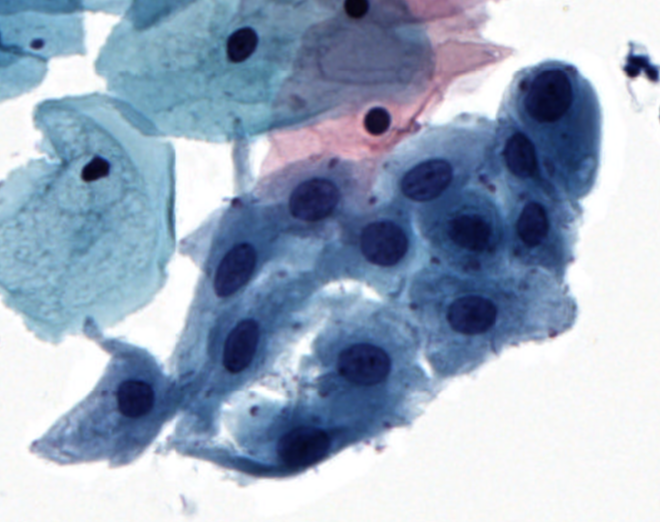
Pap test, light microscopy.
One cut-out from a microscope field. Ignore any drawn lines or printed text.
Seen here: squamous metaplasia (category: non-neoplastic finding).